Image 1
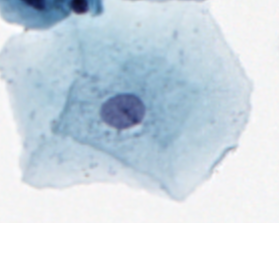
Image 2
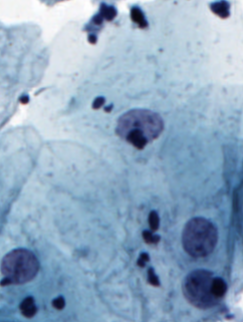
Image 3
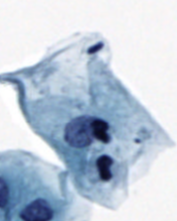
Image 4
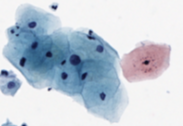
Gynecologic cytology (Pap test).
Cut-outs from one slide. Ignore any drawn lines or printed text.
Image 1: intermediate squamous cell(s)
Image 2: intermediate squamous cell(s)
Image 3: intermediate squamous cell(s)
Image 4: intermediate squamous cell(s)